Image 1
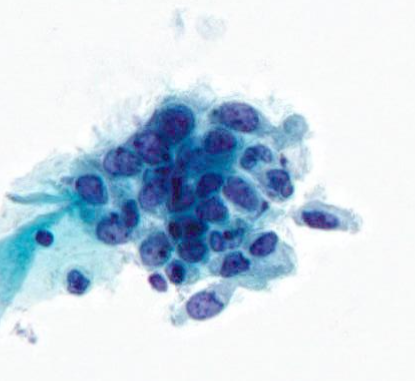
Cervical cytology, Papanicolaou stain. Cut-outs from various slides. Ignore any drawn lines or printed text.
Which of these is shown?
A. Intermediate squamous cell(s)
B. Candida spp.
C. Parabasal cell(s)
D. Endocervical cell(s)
D. Endocervical cell(s)
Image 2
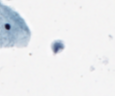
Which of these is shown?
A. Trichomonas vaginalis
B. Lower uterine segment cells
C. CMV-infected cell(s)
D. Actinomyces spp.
A. Trichomonas vaginalis